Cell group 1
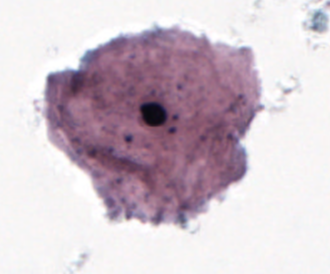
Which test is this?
Cervical cytology, Papanicolaou stain.
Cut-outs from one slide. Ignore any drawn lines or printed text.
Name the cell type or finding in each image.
Interpretation: superficial squamous cell(s).
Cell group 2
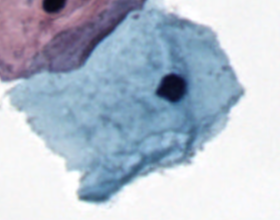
Read as superficial squamous cell(s).
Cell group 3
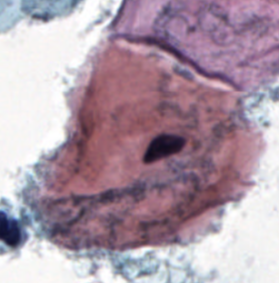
Seen here: superficial squamous cell(s) (category: normal cellular component).
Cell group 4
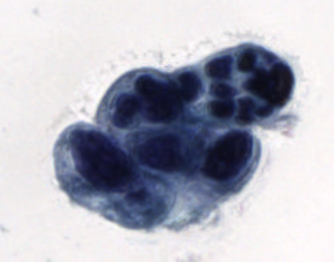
The finding here is adenocarcinoma in situ (AIS).
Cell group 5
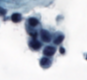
This shows atypical endocervical cells, not otherwise specified.
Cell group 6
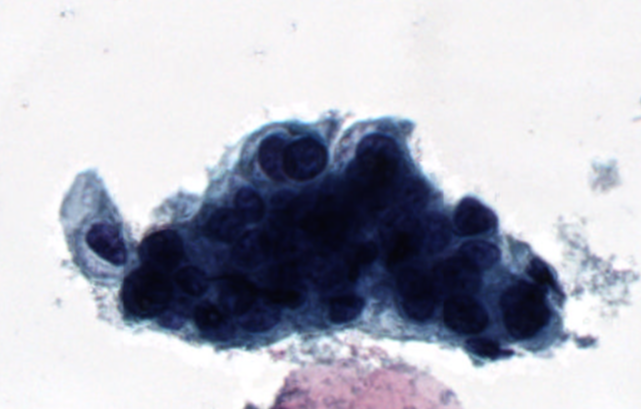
This shows adenocarcinoma in situ (AIS).
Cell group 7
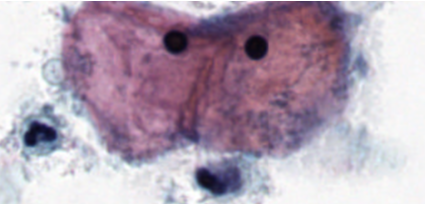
Superficial squamous cell(s).
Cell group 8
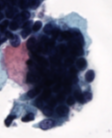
Atypical endocervical cells, not otherwise specified. Category: epithelial cell abnormality, glandular.